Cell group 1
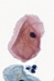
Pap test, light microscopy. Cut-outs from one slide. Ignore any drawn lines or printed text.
Finding: superficial squamous cell(s)
Category: normal cellular component
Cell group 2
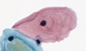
Finding: superficial squamous cell(s)
Category: normal cellular component